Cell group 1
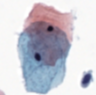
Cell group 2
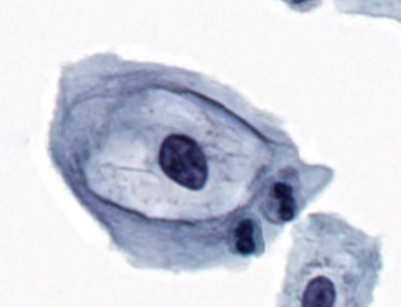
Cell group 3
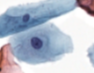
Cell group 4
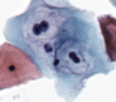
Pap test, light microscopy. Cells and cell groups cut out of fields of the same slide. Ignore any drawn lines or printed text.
{"cell_group_1": "superficial squamous cell(s)", "cell_group_2": "LSIL", "cell_group_3": "intermediate squamous cell(s)", "cell_group_4": "LSIL"}